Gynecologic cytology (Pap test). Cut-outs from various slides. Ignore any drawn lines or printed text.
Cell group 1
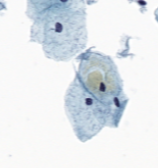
Intermediate squamous cell(s). Category: normal cellular component.
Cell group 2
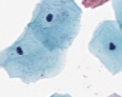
Read as intermediate squamous cell(s).
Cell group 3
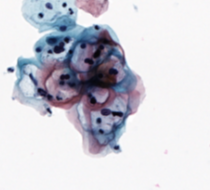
Read as LSIL.
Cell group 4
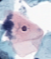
Seen here: superficial squamous cell(s) (category: normal cellular component).
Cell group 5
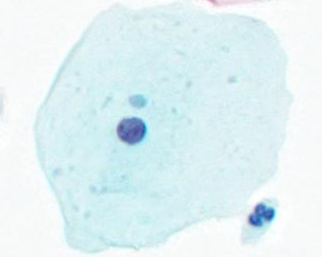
Interpretation: intermediate squamous cell(s).
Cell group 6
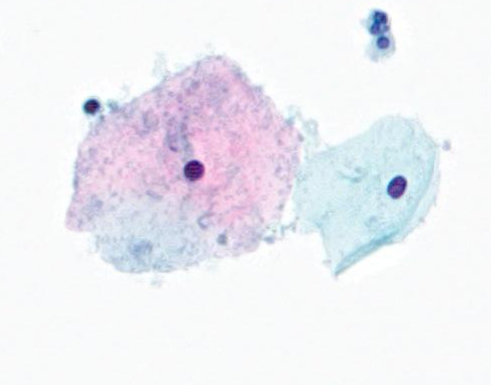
This shows superficial squamous cell(s).
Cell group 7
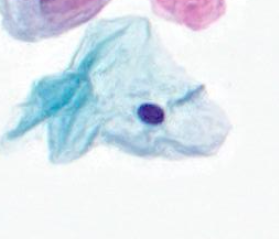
Interpretation: superficial squamous cell(s).
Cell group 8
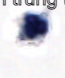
Interpretation: neutrophil(s).